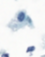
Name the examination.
Pap test, light microscopy.
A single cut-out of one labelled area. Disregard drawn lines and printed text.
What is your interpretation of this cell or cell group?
Read as intermediate squamous cell(s).